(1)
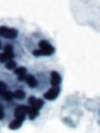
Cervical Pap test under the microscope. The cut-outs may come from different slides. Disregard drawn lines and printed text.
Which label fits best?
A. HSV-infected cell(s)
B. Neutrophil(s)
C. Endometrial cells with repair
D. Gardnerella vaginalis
B. Neutrophil(s)
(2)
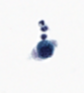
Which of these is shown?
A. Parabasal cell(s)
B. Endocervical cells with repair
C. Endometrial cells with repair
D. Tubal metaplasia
A. Parabasal cell(s)